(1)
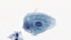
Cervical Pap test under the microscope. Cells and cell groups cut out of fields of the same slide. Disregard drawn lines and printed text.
Finding: squamous metaplasia
Category: non-neoplastic finding
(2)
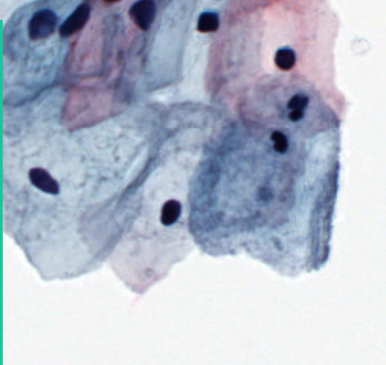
Finding: superficial squamous cell(s)
Category: normal cellular component
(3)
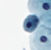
Finding: squamous metaplasia
Category: non-neoplastic finding
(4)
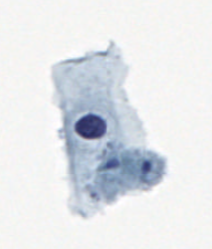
Finding: intermediate squamous cell(s)
Category: normal cellular component
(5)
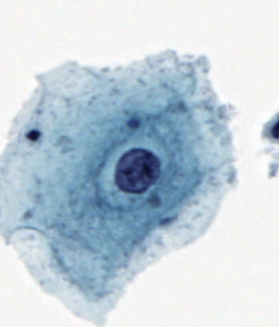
Finding: intermediate squamous cell(s)
Category: normal cellular component
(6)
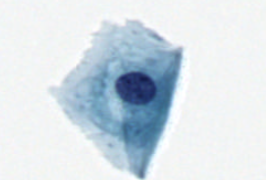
Finding: intermediate squamous cell(s)
Category: normal cellular component
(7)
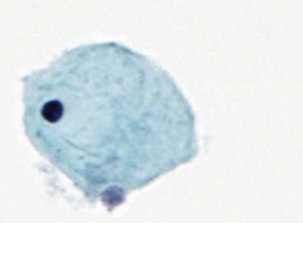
Finding: superficial squamous cell(s)
Category: normal cellular component
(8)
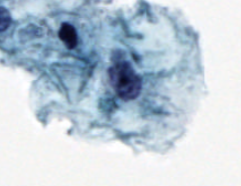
Finding: intermediate squamous cell(s)
Category: normal cellular component